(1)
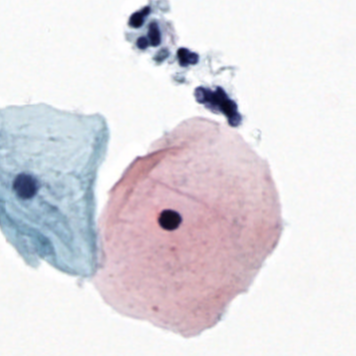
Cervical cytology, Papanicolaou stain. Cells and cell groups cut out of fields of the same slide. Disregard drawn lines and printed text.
Read as superficial squamous cell(s).
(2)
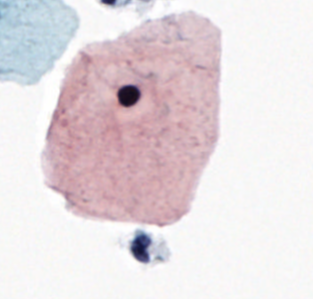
Seen here: superficial squamous cell(s) (category: normal cellular component).
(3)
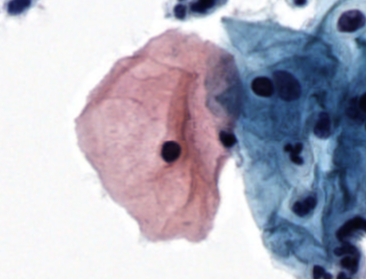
This shows superficial squamous cell(s).
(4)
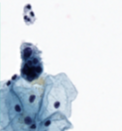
Read as low-grade squamous intraepithelial lesion (LSIL).
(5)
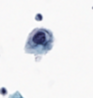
Low-grade squamous intraepithelial lesion (LSIL). Category: epithelial cell abnormality, squamous.
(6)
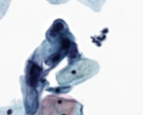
This shows low-grade squamous intraepithelial lesion (LSIL).
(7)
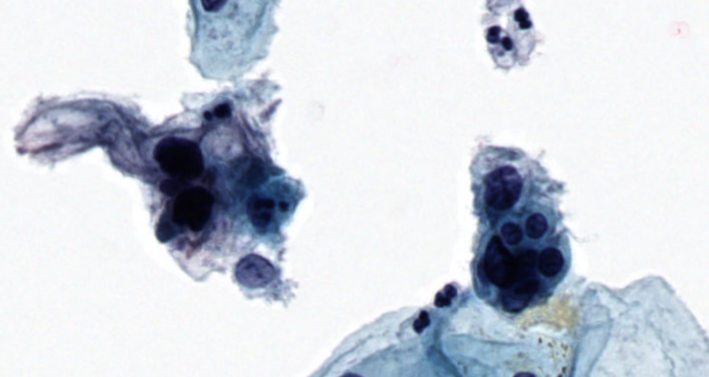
The finding here is low-grade squamous intraepithelial lesion (LSIL).
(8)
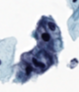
The finding here is low-grade squamous intraepithelial lesion (LSIL).